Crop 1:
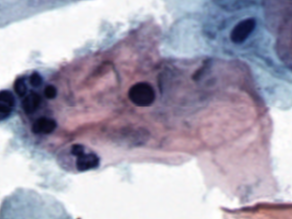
Cervical Pap test under the microscope.
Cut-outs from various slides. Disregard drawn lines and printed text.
{"finding": "superficial squamous cell(s)", "category": "normal cellular component"}
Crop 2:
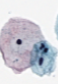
{"finding": "superficial squamous cell(s)", "category": "normal cellular component"}
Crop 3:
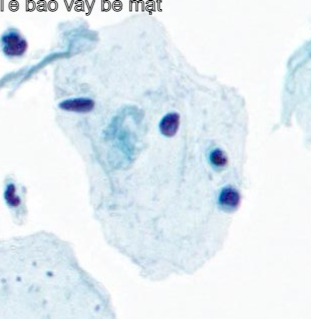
{"finding": "superficial squamous cell(s)", "category": "normal cellular component"}
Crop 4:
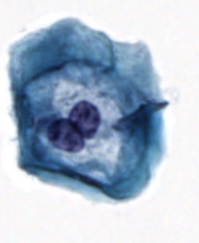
{"finding": "LSIL", "category": "epithelial cell abnormality, squamous"}
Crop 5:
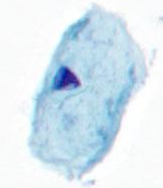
{"finding": "intermediate squamous cell(s)", "category": "normal cellular component"}